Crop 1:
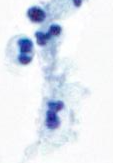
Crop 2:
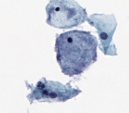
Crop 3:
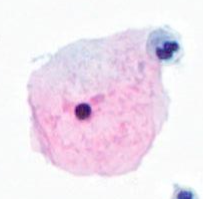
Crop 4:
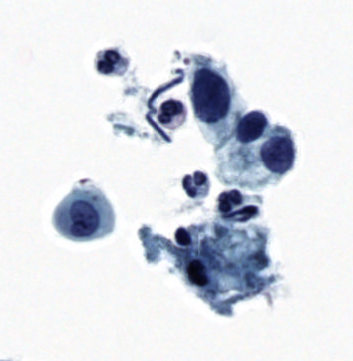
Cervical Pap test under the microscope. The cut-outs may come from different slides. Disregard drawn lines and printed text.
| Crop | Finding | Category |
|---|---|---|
| 1 | polymorphonuclear neutrophil(s) | - |
| 2 | Gardnerella vaginalis | organism |
| 3 | superficial squamous cell(s) | normal cellular component |
| 4 | HSIL | epithelial cell abnormality, squamous |